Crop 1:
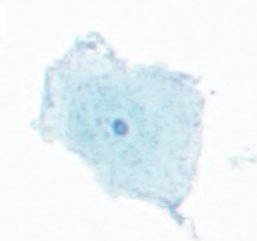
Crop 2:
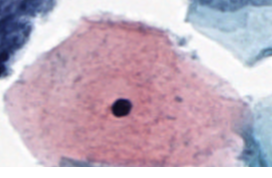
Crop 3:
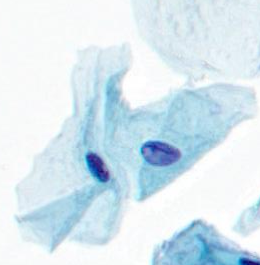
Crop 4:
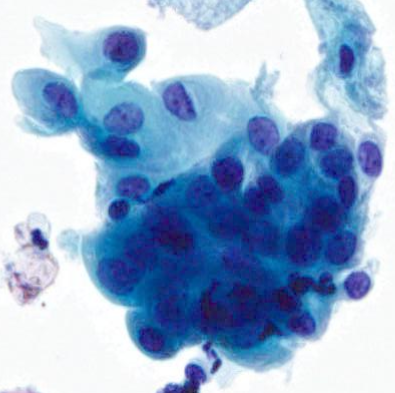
Gynecologic cytology (Pap test).
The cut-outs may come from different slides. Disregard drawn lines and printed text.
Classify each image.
Crop 1: superficial squamous cell(s)
Crop 2: superficial squamous cell(s)
Crop 3: low-grade squamous intraepithelial lesion (LSIL)
Crop 4: squamous metaplasia